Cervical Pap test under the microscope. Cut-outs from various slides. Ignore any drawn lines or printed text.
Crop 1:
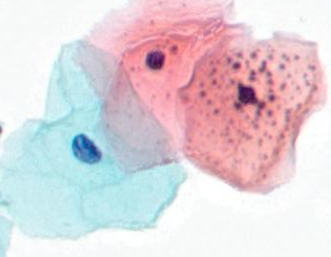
Seen here: superficial squamous cell(s) (category: normal cellular component).
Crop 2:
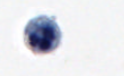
This shows polymorphonuclear neutrophil(s).
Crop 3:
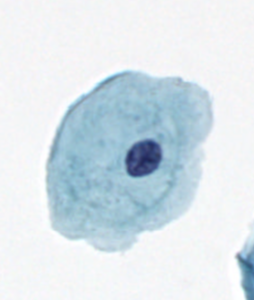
Read as intermediate squamous cell(s).